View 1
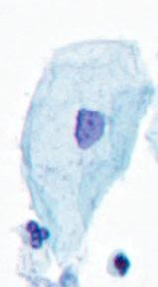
Papanicolaou-stained cervical cytology.
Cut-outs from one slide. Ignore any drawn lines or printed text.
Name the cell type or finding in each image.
Intermediate squamous cell(s).
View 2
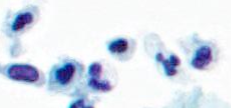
This shows polymorphonuclear neutrophil(s).
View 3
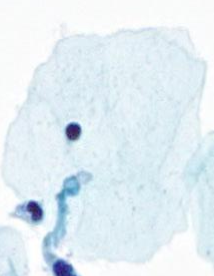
This shows intermediate squamous cell(s).
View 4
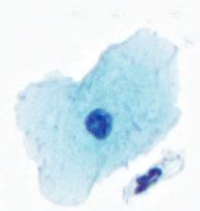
Intermediate squamous cell(s). Category: normal cellular component.
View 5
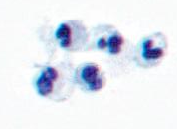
The finding here is polymorphonuclear neutrophil(s).